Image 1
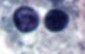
Cervical cytology, Papanicolaou stain.
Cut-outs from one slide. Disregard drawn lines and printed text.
This shows lymphocyte(s).
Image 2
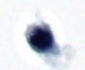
Interpretation: lymphocyte(s).
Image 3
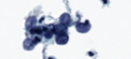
This shows endometrial cells.
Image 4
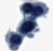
Seen here: HSIL (category: epithelial cell abnormality, squamous).
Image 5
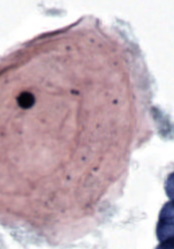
Seen here: superficial squamous cell(s) (category: normal cellular component).
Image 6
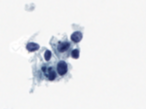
This shows atypical squamous cells, cannot exclude HSIL (ASC-H).